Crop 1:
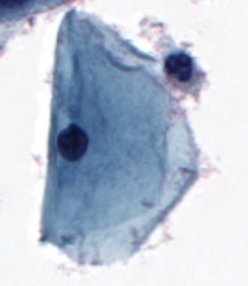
Gynecologic cytology (Pap test).
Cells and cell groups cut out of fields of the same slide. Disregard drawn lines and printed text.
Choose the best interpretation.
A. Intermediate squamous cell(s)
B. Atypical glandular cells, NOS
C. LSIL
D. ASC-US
A. Intermediate squamous cell(s)
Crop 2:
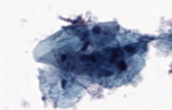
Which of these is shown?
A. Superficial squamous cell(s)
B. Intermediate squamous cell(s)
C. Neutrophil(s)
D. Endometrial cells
B. Intermediate squamous cell(s)